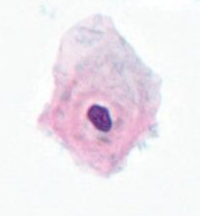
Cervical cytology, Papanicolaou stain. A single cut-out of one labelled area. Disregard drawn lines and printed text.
Keratotic change. Category: non-neoplastic finding.